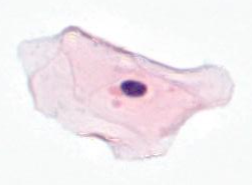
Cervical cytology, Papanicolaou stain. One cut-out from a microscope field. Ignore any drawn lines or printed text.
Read as superficial squamous cell(s).